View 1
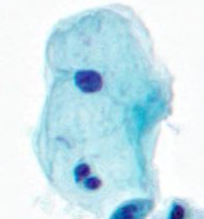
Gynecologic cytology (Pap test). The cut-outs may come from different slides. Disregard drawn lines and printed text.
Superficial squamous cell(s).
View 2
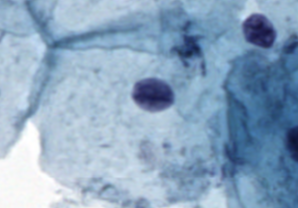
Intermediate squamous cell(s).
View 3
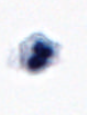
The finding here is polymorphonuclear neutrophil(s).
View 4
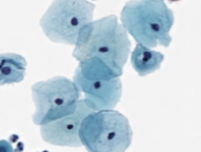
Seen here: intermediate squamous cell(s) (category: normal cellular component).
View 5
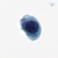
Read as atypical squamous cells, cannot exclude HSIL (ASC-H).
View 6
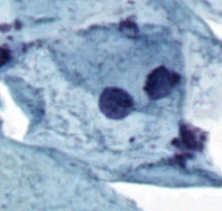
Read as intermediate squamous cell(s).
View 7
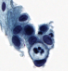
Seen here: high-grade squamous intraepithelial lesion (HSIL) (category: epithelial cell abnormality, squamous).
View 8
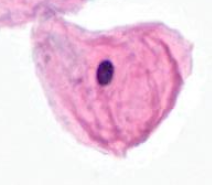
The finding here is superficial squamous cell(s).